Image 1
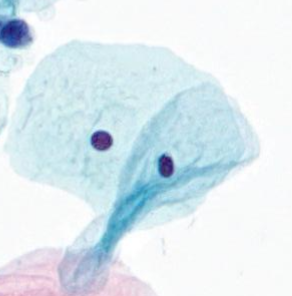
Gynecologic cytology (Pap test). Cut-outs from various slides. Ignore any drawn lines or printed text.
Seen here: superficial squamous cell(s) (category: normal cellular component).
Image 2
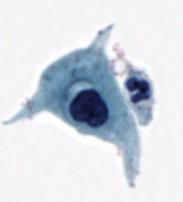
Interpretation: squamous metaplasia.